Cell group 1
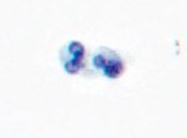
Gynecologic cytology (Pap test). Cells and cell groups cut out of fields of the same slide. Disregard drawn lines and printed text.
Finding: neutrophil(s)
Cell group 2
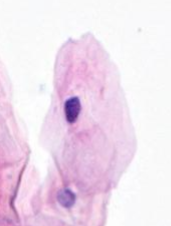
Finding: superficial squamous cell(s)
Category: normal cellular component
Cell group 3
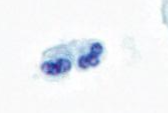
Finding: neutrophil(s)
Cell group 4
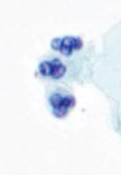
Finding: neutrophil(s)
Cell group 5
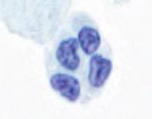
Finding: histiocyte(s)